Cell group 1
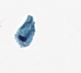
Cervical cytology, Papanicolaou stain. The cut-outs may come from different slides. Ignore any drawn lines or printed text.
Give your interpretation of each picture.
Interpretation: squamous metaplasia.
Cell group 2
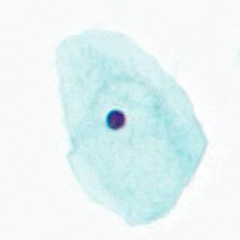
Superficial squamous cell(s). Category: normal cellular component.
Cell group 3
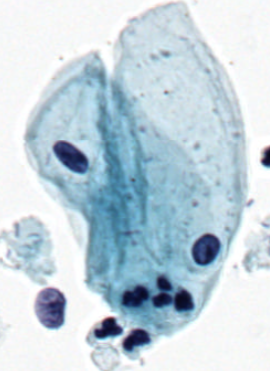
Seen here: intermediate squamous cell(s) (category: normal cellular component).
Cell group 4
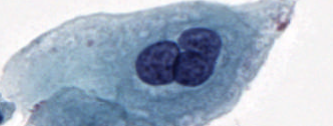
ASC-US.